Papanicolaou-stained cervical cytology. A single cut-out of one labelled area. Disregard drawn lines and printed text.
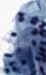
{"finding": "neutrophil(s)"}